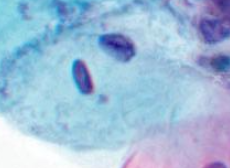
Cervical cytology, Papanicolaou stain.
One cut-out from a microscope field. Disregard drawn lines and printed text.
Interpretation: superficial squamous cell(s).